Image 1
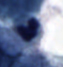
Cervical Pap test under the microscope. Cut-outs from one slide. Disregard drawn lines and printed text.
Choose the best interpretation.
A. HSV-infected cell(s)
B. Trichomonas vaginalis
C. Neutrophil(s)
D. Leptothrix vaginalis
C. Neutrophil(s)
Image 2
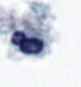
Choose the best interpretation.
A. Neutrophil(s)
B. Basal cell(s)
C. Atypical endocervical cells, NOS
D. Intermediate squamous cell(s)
A. Neutrophil(s)